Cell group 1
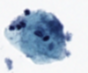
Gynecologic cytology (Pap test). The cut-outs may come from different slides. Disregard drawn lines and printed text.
Interpretation: shift in flora suggestive of bacterial vaginosis.
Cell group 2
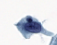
Read as LSIL.
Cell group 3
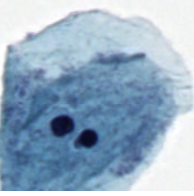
Read as superficial squamous cell(s).
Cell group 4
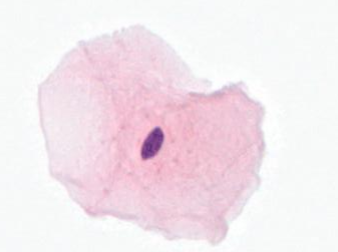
Read as superficial squamous cell(s).
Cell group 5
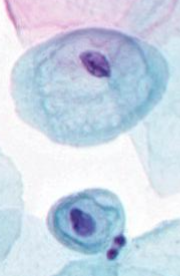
Read as ASC-US.